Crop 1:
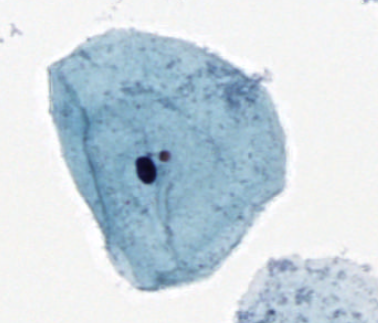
Cervical Pap test under the microscope.
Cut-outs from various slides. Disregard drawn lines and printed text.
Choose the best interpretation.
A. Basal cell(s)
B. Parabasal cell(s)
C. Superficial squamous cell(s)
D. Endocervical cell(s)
C. Superficial squamous cell(s)
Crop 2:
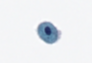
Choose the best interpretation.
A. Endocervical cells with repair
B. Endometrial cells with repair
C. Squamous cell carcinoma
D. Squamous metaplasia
D. Squamous metaplasia